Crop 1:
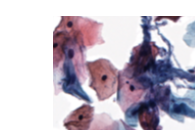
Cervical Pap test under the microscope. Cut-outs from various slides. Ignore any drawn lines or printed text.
The finding here is Candida spp.
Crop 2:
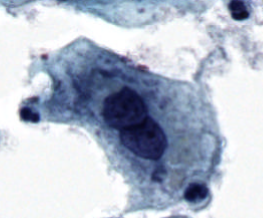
Low-grade squamous intraepithelial lesion (LSIL). Category: epithelial cell abnormality, squamous.
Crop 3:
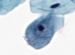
The finding here is squamous metaplasia.
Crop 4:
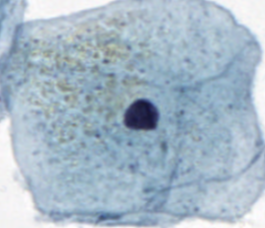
Read as superficial squamous cell(s).
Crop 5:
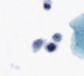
Seen here: Trichomonas vaginalis (category: organism).
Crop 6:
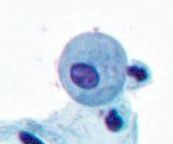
Seen here: parabasal cell(s) (category: normal cellular component).
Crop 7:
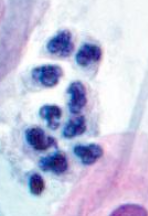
Interpretation: neutrophil(s).
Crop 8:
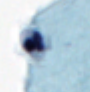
The finding here is neutrophil(s).